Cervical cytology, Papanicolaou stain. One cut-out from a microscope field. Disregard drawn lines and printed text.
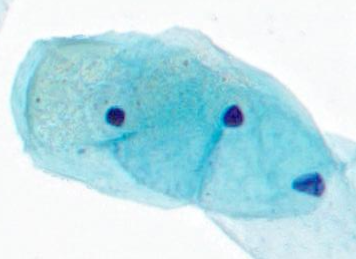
Superficial squamous cell(s). Category: normal cellular component.